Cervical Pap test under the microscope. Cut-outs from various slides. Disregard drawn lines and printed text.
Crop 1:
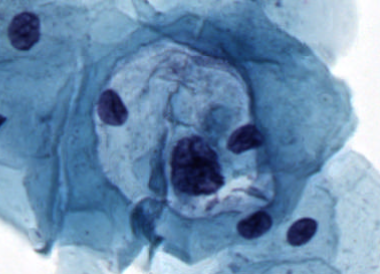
The finding here is low-grade squamous intraepithelial lesion (LSIL).
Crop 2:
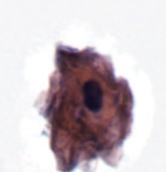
Read as superficial squamous cell(s).
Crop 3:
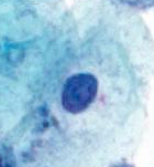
ASC-US.
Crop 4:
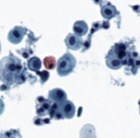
The finding here is squamous metaplasia.
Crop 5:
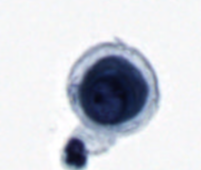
Read as ASC-H.
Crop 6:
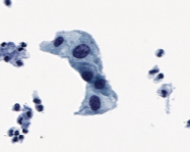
Interpretation: low-grade squamous intraepithelial lesion (LSIL).
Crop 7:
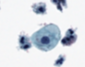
Parabasal cell(s).
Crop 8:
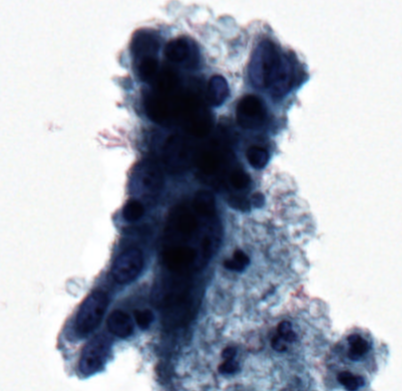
This shows atypical endometrial cells, NOS.